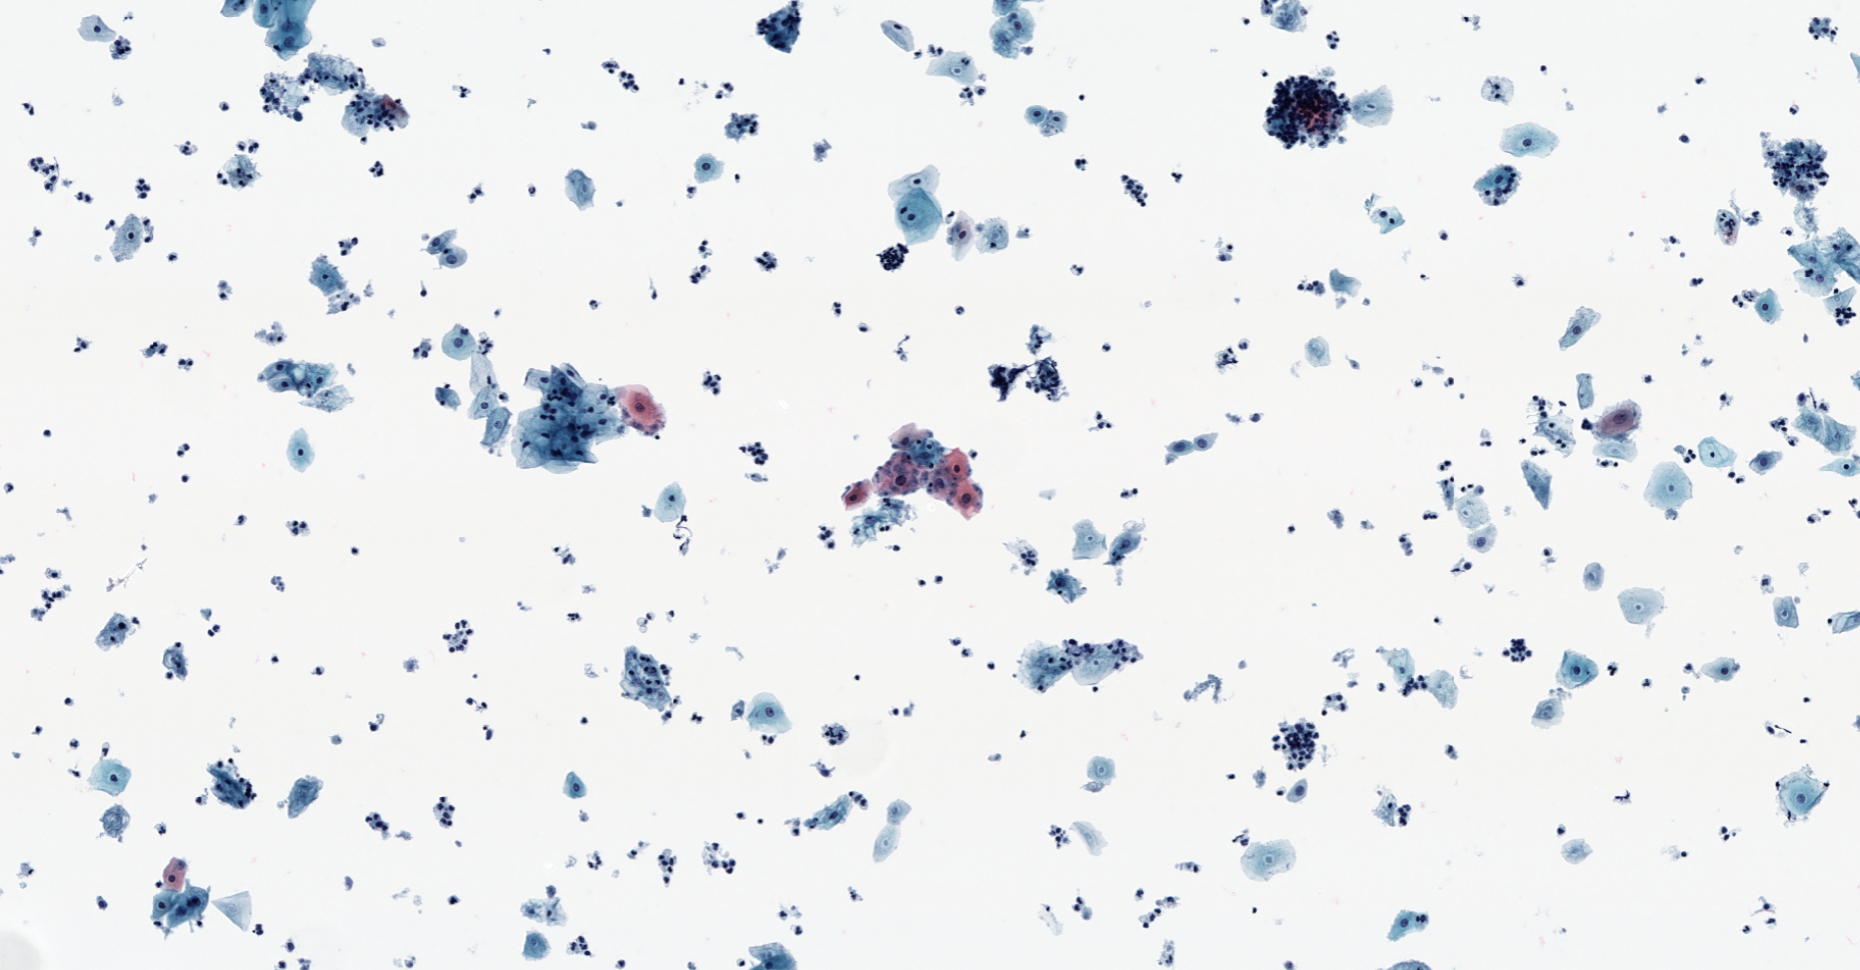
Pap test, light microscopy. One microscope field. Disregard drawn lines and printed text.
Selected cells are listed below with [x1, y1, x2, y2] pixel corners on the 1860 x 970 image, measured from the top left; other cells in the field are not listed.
Squamous cell(s) with repair at [806, 403, 1038, 525]